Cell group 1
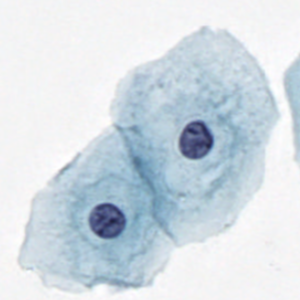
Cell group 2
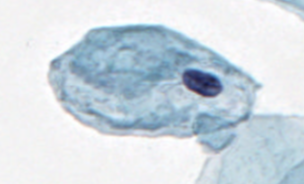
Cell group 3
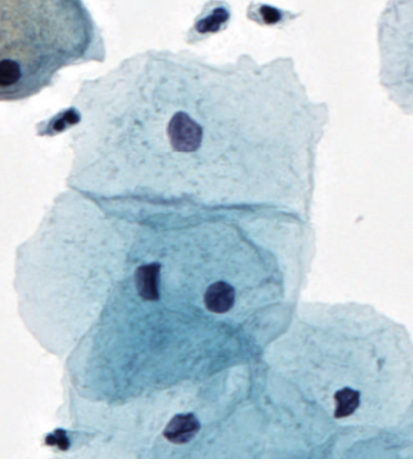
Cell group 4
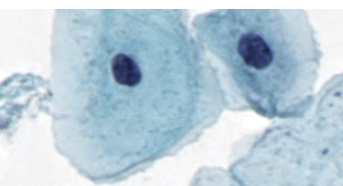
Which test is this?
Papanicolaou-stained cervical cytology.
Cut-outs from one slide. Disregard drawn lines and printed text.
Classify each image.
Cell group 1: intermediate squamous cell(s)
Cell group 2: intermediate squamous cell(s)
Cell group 3: intermediate squamous cell(s)
Cell group 4: intermediate squamous cell(s)